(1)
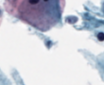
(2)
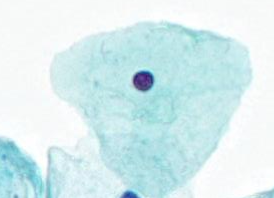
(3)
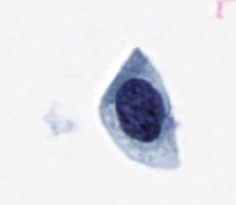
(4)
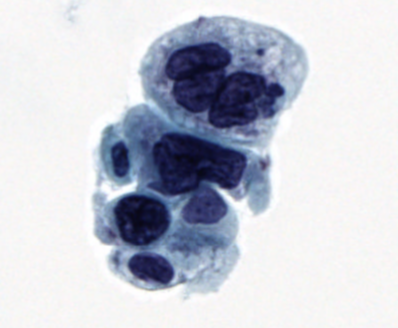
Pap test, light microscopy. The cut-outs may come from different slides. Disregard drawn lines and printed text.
Image 1: Trichomonas vaginalis
Image 2: superficial squamous cell(s)
Image 3: ASC-H
Image 4: ASC-H